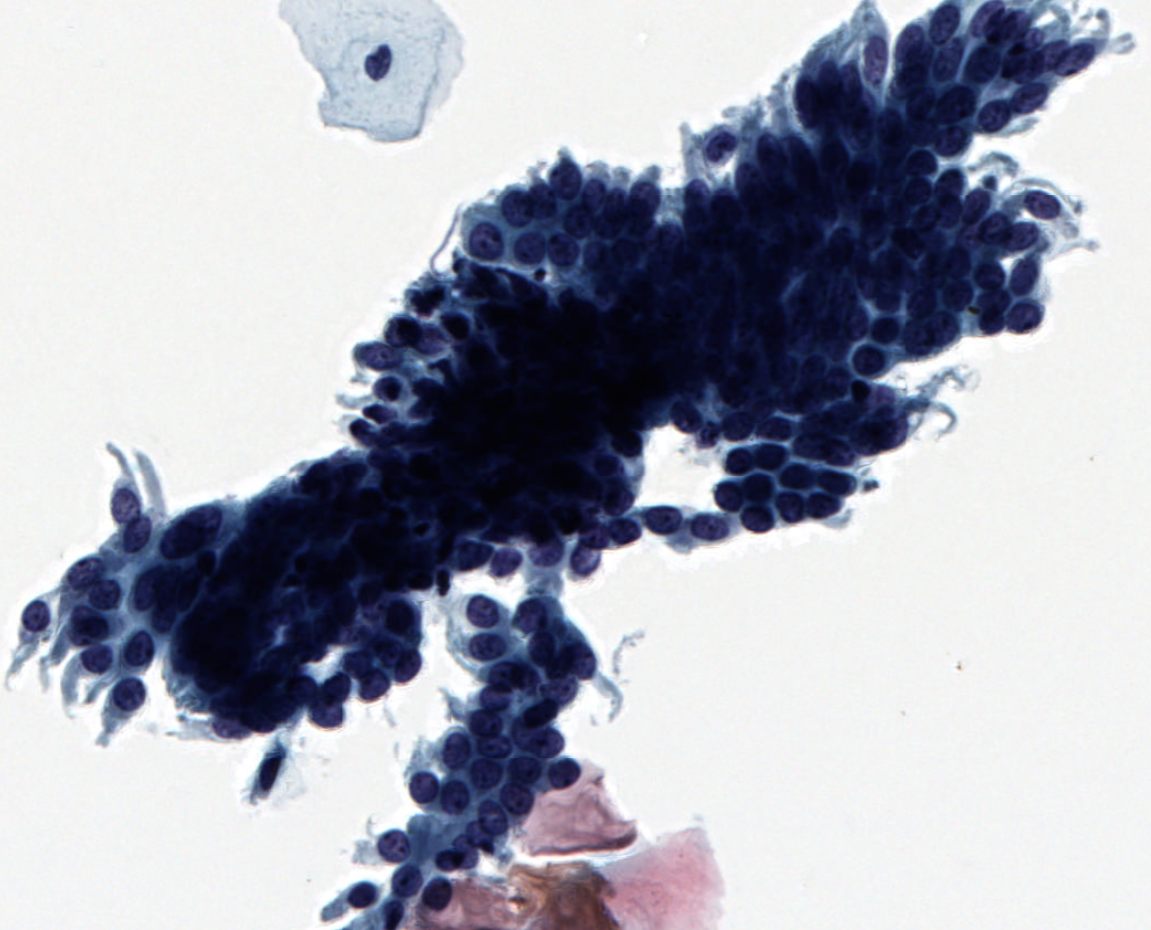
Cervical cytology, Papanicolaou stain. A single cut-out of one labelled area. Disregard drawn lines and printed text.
Read as endocervical cell(s).